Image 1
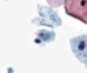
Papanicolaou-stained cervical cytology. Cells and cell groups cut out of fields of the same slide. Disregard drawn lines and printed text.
Trichomonas vaginalis.
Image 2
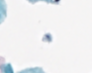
Seen here: Trichomonas vaginalis (category: organism).
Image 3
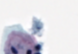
Seen here: Trichomonas vaginalis (category: organism).
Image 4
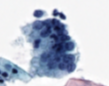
Endocervical cell(s). Category: normal cellular component.
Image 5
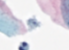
Trichomonas vaginalis.